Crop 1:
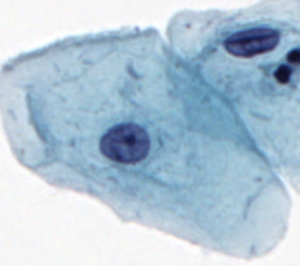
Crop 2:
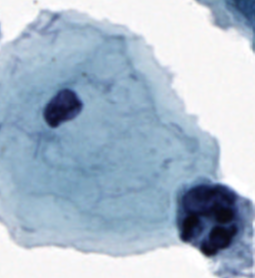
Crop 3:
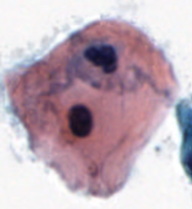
Pap test, light microscopy.
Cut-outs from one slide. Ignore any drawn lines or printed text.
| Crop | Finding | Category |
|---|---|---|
| 1 | intermediate squamous cell(s) | normal cellular component |
| 2 | superficial squamous cell(s) | normal cellular component |
| 3 | superficial squamous cell(s) | normal cellular component |